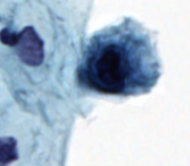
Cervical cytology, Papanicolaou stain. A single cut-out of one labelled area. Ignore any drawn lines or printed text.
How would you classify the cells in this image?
This shows squamous metaplasia.